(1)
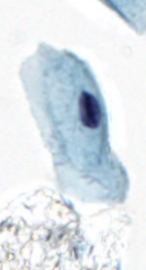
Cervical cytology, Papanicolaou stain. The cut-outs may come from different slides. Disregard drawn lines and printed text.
Interpretation: intermediate squamous cell(s).
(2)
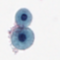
This shows parabasal cell(s).
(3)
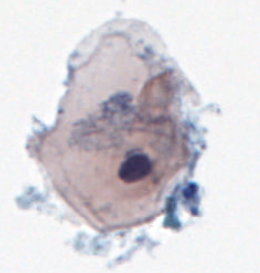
Read as intermediate squamous cell(s).
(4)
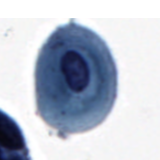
Squamous metaplasia. Category: non-neoplastic finding.